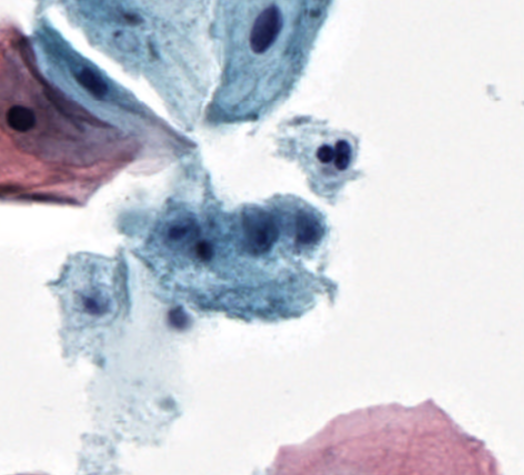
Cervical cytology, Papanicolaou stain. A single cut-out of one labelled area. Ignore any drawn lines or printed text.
Trichomonas vaginalis. Category: organism.